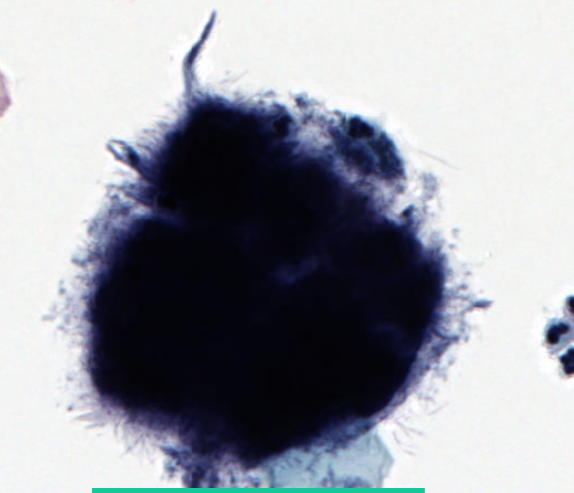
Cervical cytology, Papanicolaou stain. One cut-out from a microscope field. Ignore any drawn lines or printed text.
Read as bacteria morphologically consistent with Actinomyces spp.